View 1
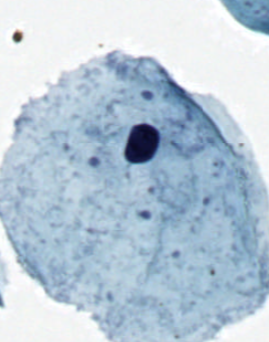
Gynecologic cytology (Pap test).
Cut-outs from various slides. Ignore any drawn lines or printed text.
Intermediate squamous cell(s).
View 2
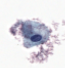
Read as squamous metaplasia.
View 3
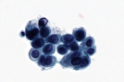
Interpretation: high-grade squamous intraepithelial lesion (HSIL).
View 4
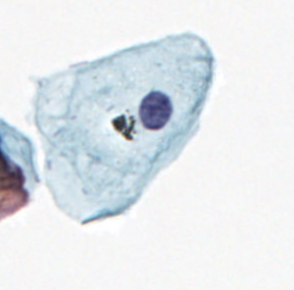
Intermediate squamous cell(s).
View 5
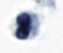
Interpretation: polymorphonuclear neutrophil(s).